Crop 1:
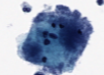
Cervical cytology, Papanicolaou stain.
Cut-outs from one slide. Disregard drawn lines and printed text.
Read as shift in flora suggestive of bacterial vaginosis.
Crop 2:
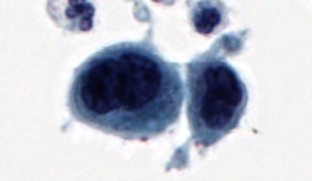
HSIL.
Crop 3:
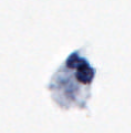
Neutrophil(s).
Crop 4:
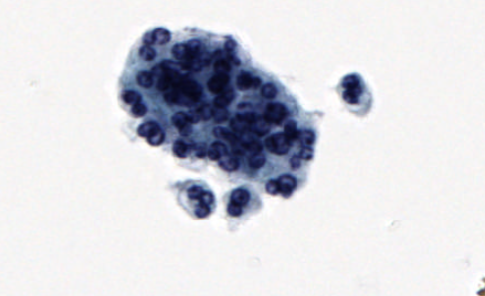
Interpretation: neutrophil(s).
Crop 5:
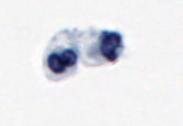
The finding here is neutrophil(s).
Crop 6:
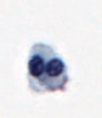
This shows neutrophil(s).